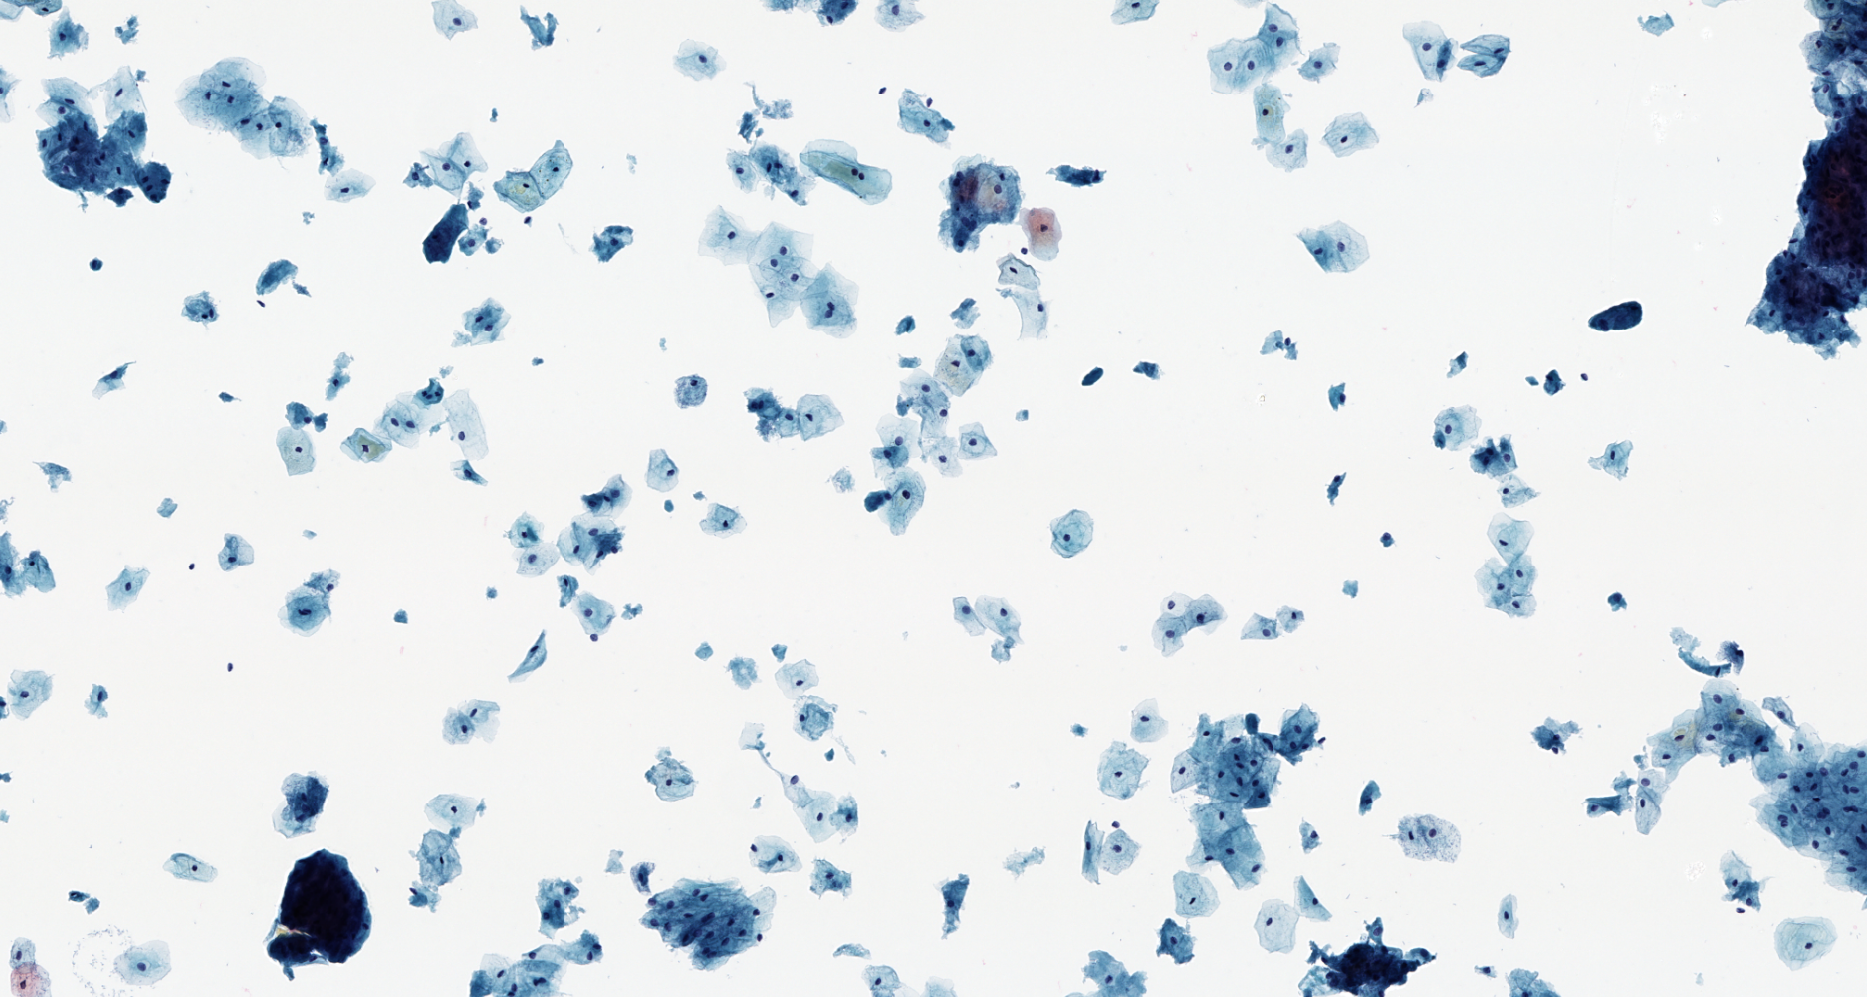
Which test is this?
Papanicolaou-stained cervical cytology.
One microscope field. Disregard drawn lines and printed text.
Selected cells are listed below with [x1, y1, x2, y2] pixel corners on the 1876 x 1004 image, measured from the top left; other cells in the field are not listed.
- [876, 347, 1010, 550]: intermediate squamous cell(s)
- [1189, 9, 1406, 188]: intermediate squamous cell(s)